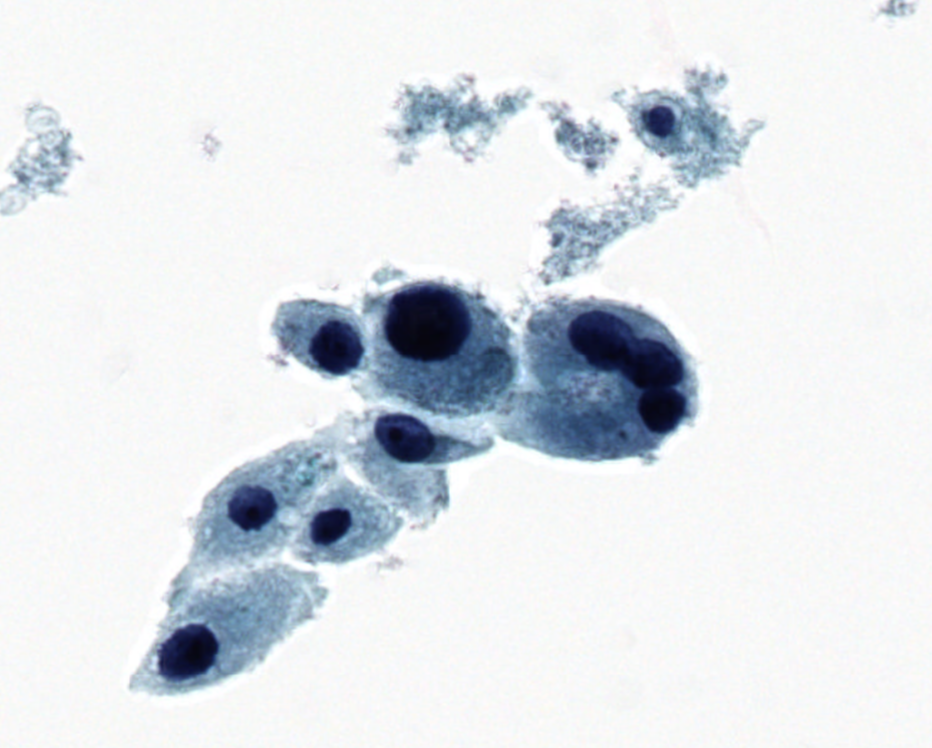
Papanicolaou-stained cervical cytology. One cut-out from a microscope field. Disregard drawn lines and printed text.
Finding: atypical endocervical cells, NOS
Category: epithelial cell abnormality, glandular